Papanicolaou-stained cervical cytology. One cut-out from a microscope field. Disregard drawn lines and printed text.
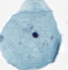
Read as superficial squamous cell(s).